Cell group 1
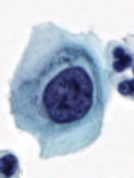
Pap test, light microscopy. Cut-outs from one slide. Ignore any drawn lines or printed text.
The finding here is low-grade squamous intraepithelial lesion (LSIL).
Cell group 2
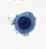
This shows HSIL.
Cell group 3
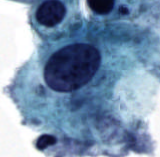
The finding here is low-grade squamous intraepithelial lesion (LSIL).
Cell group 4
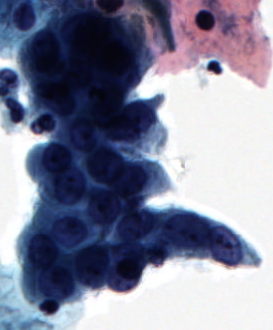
HSIL.